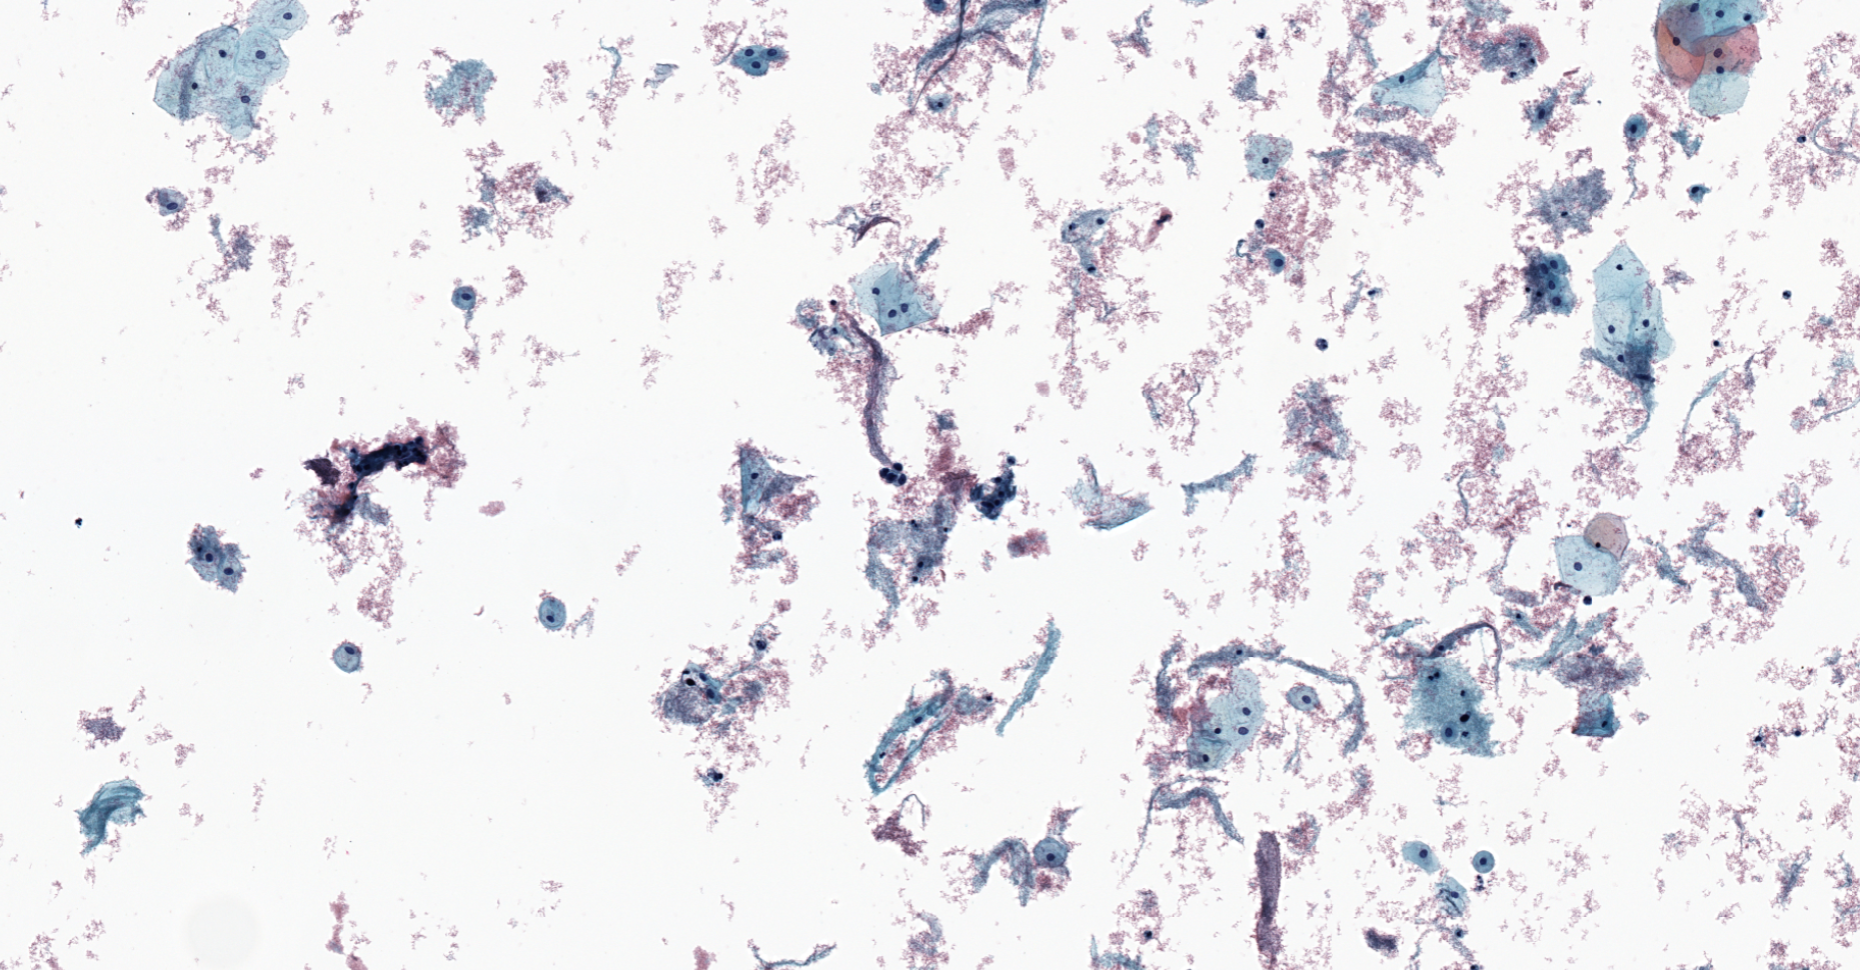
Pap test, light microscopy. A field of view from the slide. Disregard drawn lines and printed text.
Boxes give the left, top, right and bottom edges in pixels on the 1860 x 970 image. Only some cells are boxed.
Squamous metaplasia at left=137, top=168, right=202, bottom=236
Squamous metaplasia at left=431, top=264, right=508, bottom=326
Squamous metaplasia at left=730, top=38, right=802, bottom=90
Squamous metaplasia at left=1261, top=232, right=1319, bottom=293
Squamous metaplasia at left=1617, top=101, right=1671, bottom=163
Squamous metaplasia at left=1678, top=181, right=1720, bottom=214